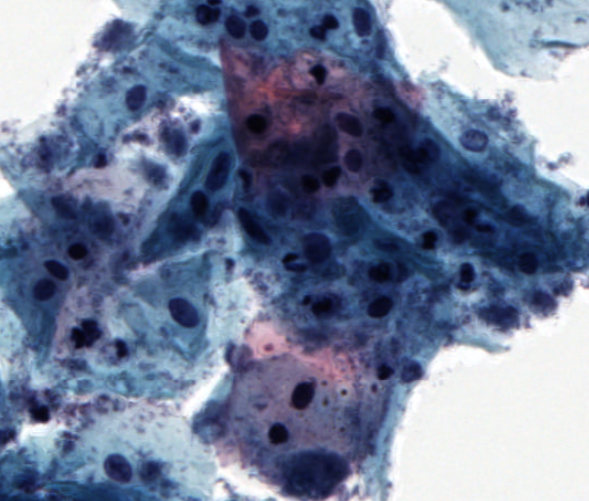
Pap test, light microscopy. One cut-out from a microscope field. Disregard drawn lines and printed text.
This shows shift in flora suggestive of bacterial vaginosis.